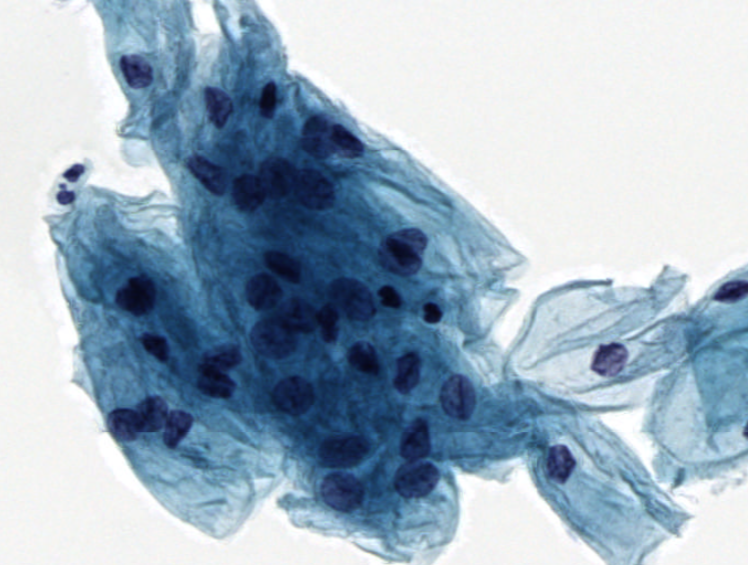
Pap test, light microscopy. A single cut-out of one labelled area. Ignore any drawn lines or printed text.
{"finding": "intermediate squamous cell(s)", "category": "normal cellular component"}